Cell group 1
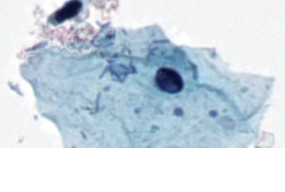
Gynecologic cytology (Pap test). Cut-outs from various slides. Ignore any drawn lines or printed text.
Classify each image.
Intermediate squamous cell(s). Category: normal cellular component.
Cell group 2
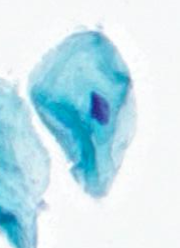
Seen here: superficial squamous cell(s) (category: normal cellular component).
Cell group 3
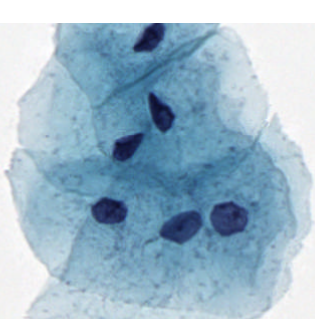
Intermediate squamous cell(s). Category: normal cellular component.
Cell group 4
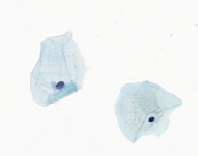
Intermediate squamous cell(s). Category: normal cellular component.
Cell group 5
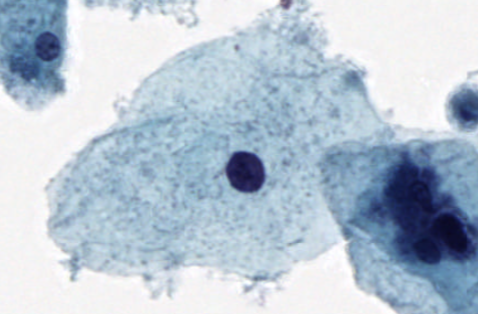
Read as shift in flora suggestive of bacterial vaginosis.